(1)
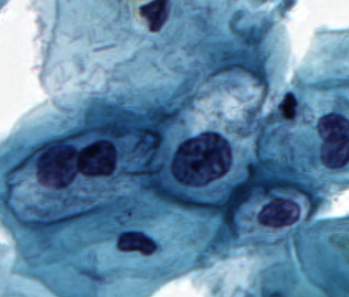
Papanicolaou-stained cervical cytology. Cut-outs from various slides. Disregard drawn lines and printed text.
Seen here: LSIL (category: epithelial cell abnormality, squamous).
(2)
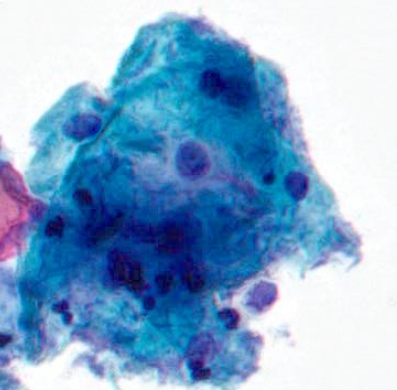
Read as Gardnerella vaginalis.
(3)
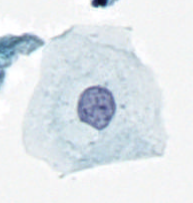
Seen here: intermediate squamous cell(s) (category: normal cellular component).
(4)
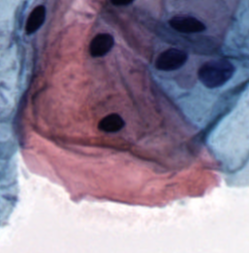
The finding here is superficial squamous cell(s).
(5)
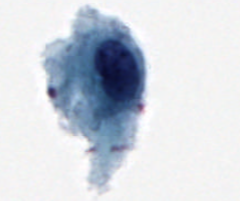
Interpretation: atypical squamous cells of undetermined significance (ASC-US).
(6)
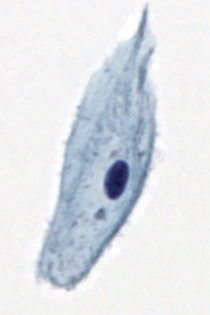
Seen here: superficial squamous cell(s) (category: normal cellular component).